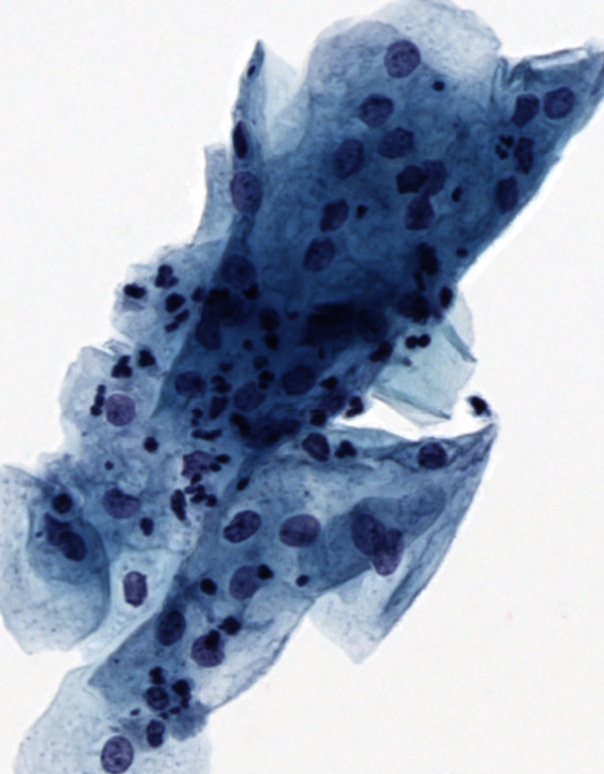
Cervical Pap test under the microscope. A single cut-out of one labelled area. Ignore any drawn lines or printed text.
Intermediate squamous cell(s).